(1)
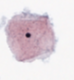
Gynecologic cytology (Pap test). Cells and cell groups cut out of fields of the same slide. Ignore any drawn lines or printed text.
Read as superficial squamous cell(s).
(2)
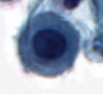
This shows parabasal cell(s).
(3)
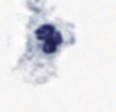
The finding here is neutrophil(s).
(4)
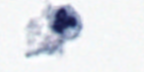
This shows neutrophil(s).